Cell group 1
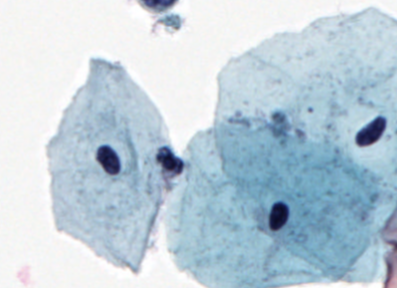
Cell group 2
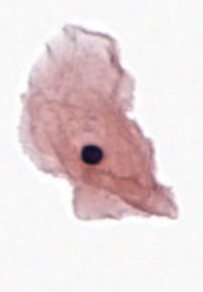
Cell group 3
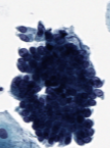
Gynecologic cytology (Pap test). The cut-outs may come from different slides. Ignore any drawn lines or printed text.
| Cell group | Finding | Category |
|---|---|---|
| 1 | intermediate squamous cell(s) | normal cellular component |
| 2 | superficial squamous cell(s) | normal cellular component |
| 3 | endocervical cell(s) | normal cellular component |